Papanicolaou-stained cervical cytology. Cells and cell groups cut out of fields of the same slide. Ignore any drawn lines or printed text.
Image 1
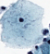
Interpretation: intermediate squamous cell(s).
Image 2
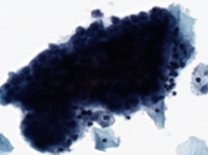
Endocervical cell(s). Category: normal cellular component.
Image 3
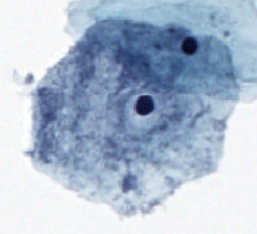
The finding here is Gardnerella vaginalis.
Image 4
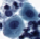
Interpretation: parabasal cell(s).
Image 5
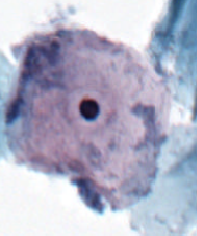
Read as Gardnerella vaginalis.